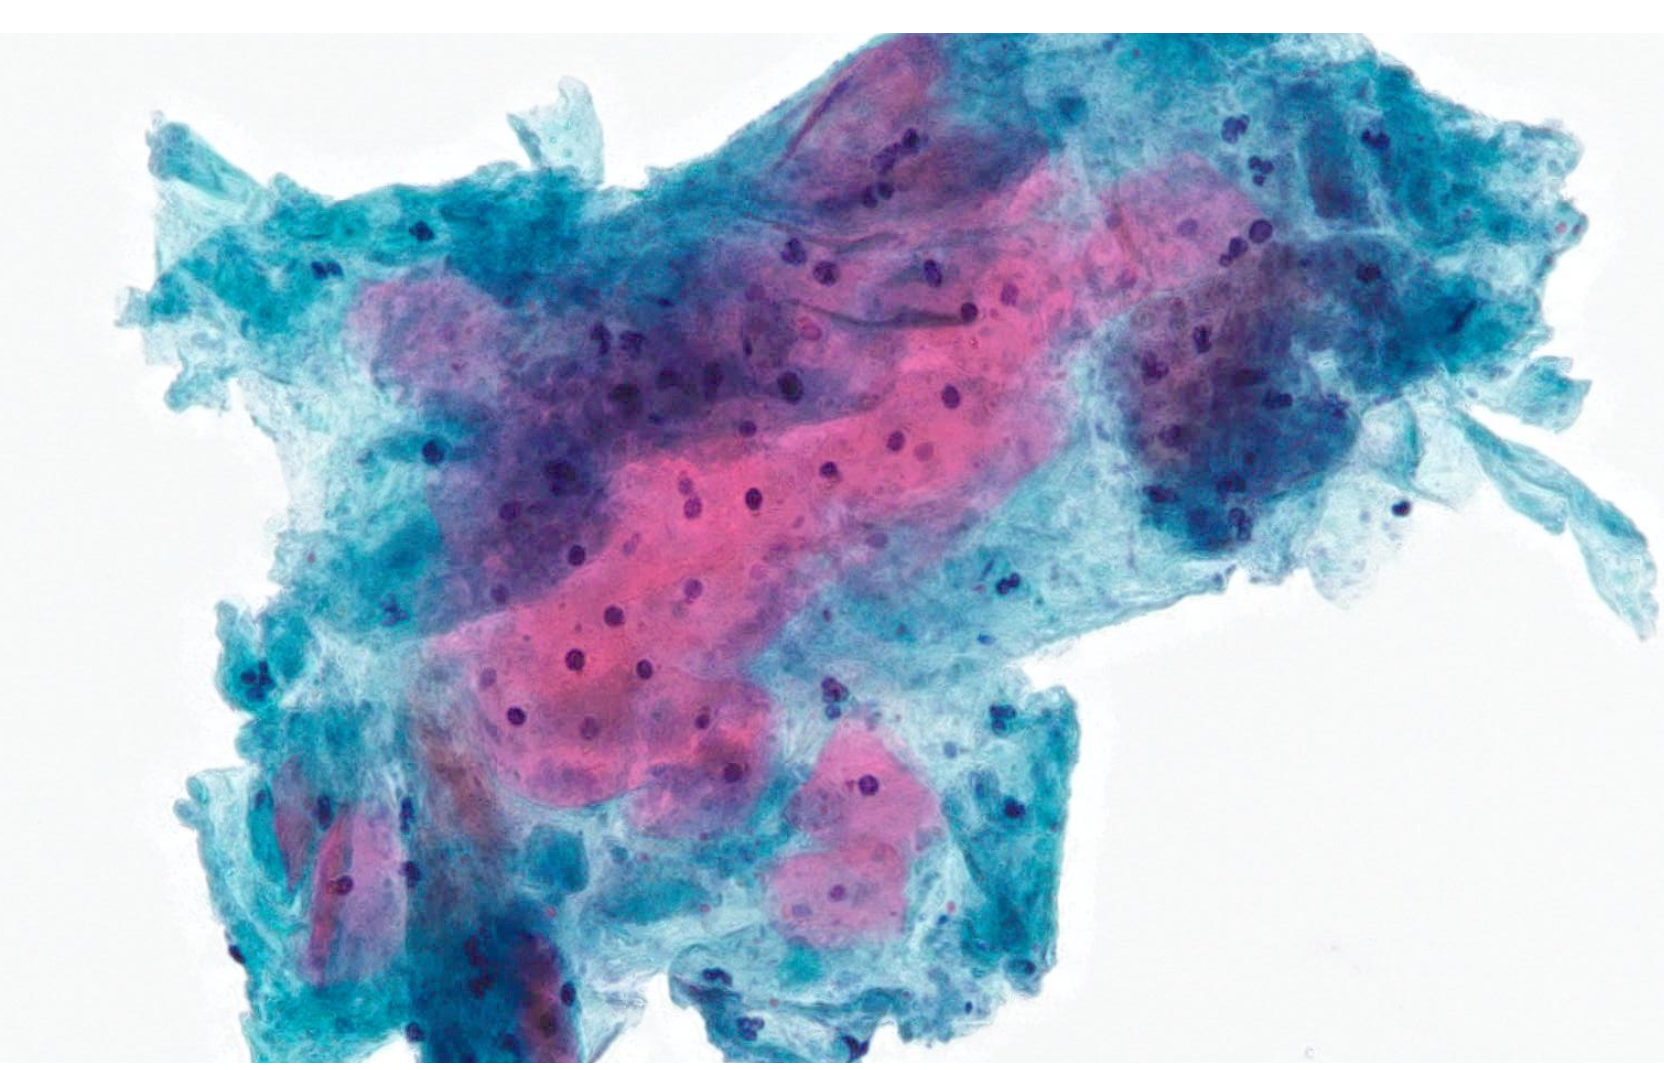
Cervical cytology, Papanicolaou stain.
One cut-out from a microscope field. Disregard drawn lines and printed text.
The finding here is superficial squamous cell(s).